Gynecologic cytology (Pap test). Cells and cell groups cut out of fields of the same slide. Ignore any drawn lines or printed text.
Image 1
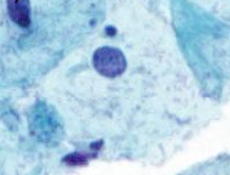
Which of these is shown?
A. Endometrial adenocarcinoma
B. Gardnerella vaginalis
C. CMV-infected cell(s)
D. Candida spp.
B. Gardnerella vaginalis
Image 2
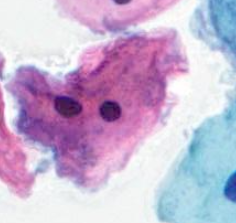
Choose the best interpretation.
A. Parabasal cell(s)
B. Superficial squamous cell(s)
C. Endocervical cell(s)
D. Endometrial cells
B. Superficial squamous cell(s)